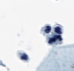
Papanicolaou-stained cervical cytology.
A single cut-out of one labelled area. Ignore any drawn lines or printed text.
Read as neutrophil(s).